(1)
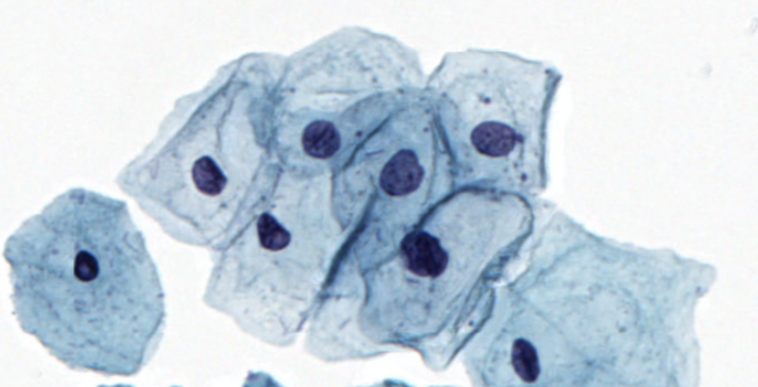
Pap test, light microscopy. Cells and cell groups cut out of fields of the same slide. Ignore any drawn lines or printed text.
Squamous cell(s) with repair.
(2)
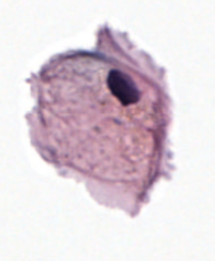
Seen here: superficial squamous cell(s) (category: normal cellular component).
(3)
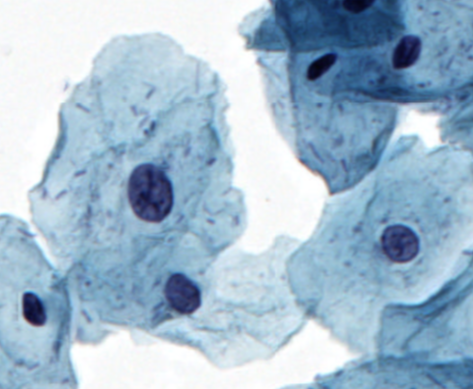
Squamous cell(s) with repair.
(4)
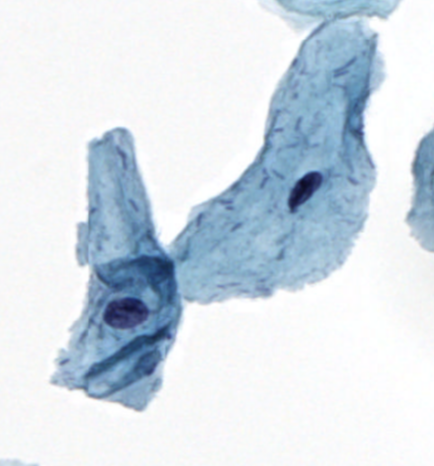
Intermediate squamous cell(s).
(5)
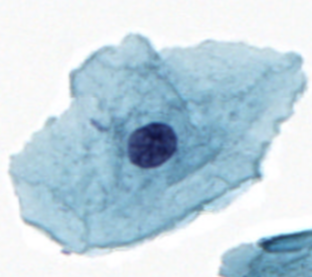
The finding here is intermediate squamous cell(s).
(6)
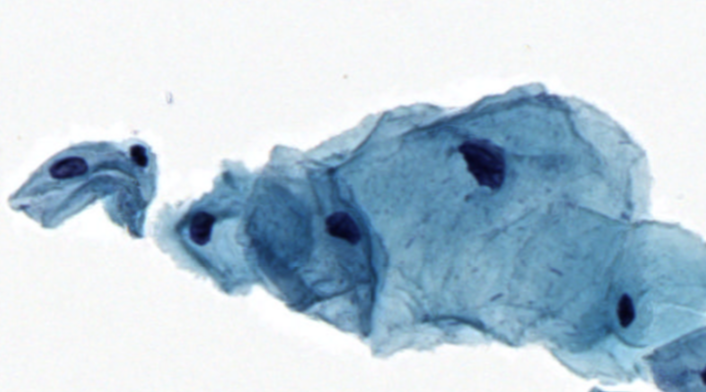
Seen here: intermediate squamous cell(s) (category: normal cellular component).
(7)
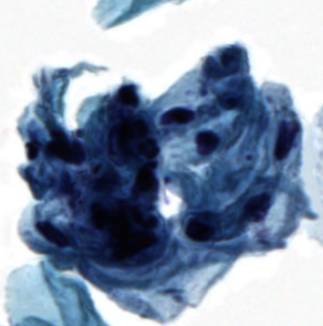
The finding here is parabasal cell(s).
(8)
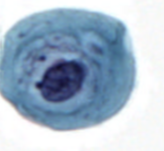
Read as ASC-US.